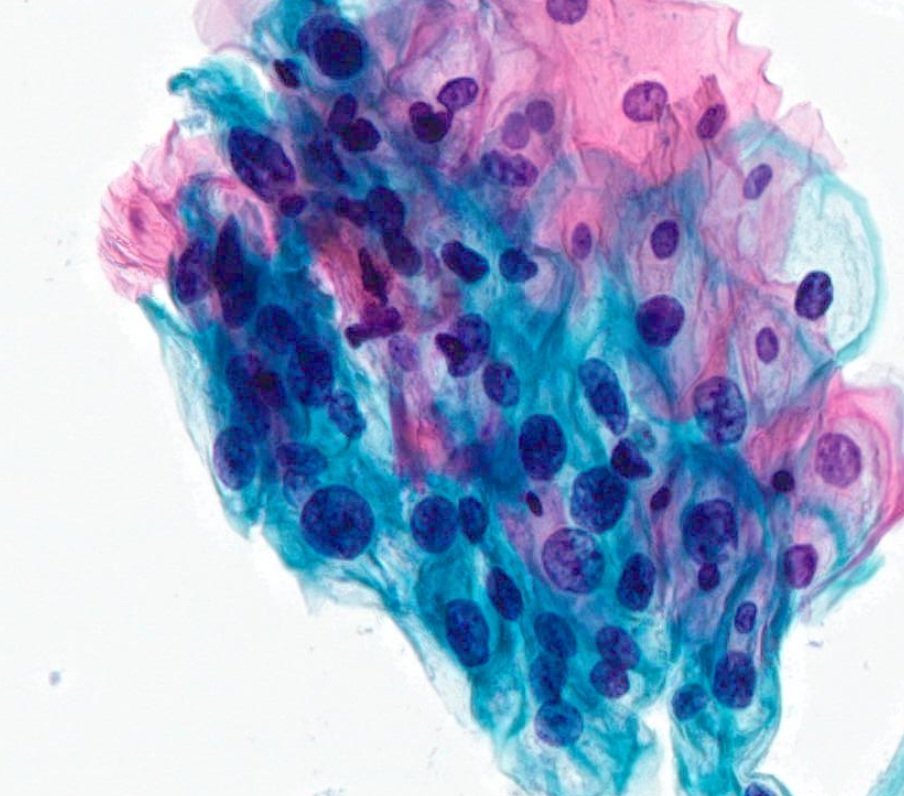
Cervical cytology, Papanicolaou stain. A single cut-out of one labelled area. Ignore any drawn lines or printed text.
Finding: LSIL
Category: epithelial cell abnormality, squamous